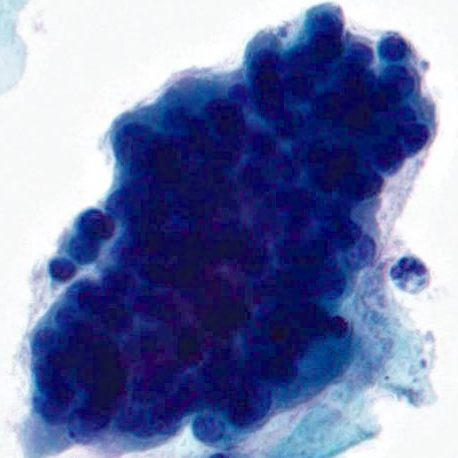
Cervical cytology, Papanicolaou stain.
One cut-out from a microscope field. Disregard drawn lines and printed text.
Finding: endometrial cells